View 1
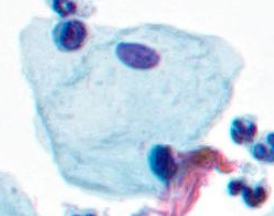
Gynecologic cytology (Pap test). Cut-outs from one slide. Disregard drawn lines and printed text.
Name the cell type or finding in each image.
Read as intermediate squamous cell(s).
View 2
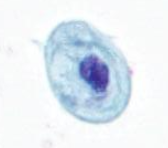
The finding here is atypical squamous cells, cannot exclude HSIL (ASC-H).
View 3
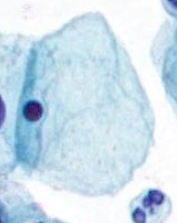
Read as superficial squamous cell(s).
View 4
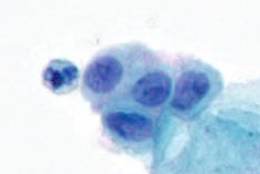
Interpretation: atypical squamous cells, cannot exclude HSIL (ASC-H).
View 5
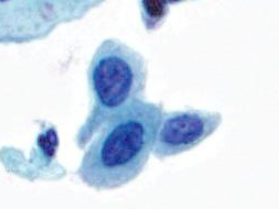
Read as atypical squamous cells, cannot exclude HSIL (ASC-H).